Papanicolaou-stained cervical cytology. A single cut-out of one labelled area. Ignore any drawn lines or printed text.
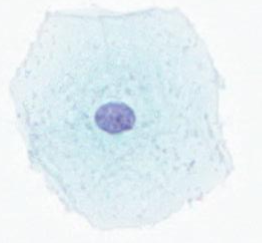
The finding here is intermediate squamous cell(s).